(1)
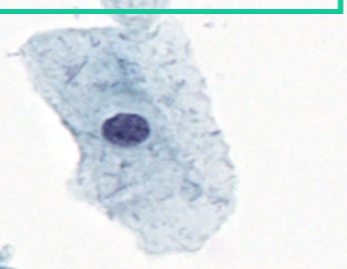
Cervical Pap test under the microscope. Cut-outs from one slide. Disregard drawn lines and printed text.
This shows intermediate squamous cell(s).
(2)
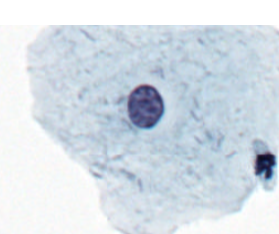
Read as intermediate squamous cell(s).
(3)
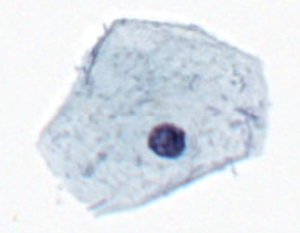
This shows intermediate squamous cell(s).
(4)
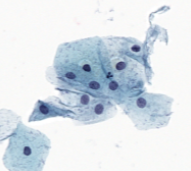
This shows intermediate squamous cell(s).